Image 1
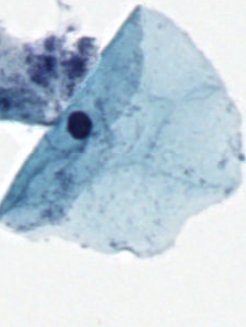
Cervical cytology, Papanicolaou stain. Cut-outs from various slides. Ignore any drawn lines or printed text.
Finding: superficial squamous cell(s)
Category: normal cellular component
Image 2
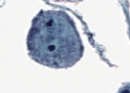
Finding: superficial squamous cell(s)
Category: normal cellular component
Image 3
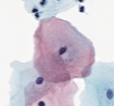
Finding: superficial squamous cell(s)
Category: normal cellular component
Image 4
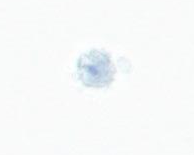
Finding: Trichomonas vaginalis
Category: organism